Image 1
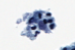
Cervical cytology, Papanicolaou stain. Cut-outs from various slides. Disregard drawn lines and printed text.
This shows polymorphonuclear neutrophil(s).
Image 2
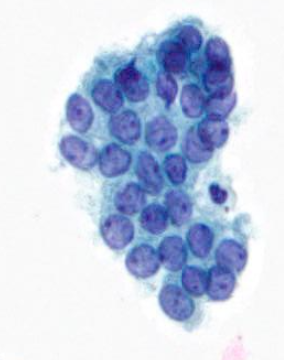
Read as endocervical glandular cell(s).
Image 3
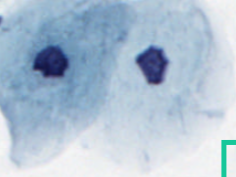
This shows superficial squamous cell(s).
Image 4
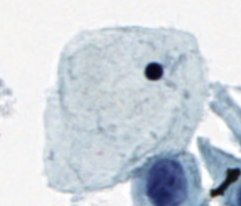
Seen here: superficial squamous cell(s) (category: normal cellular component).
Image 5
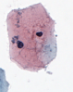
Superficial squamous cell(s). Category: normal cellular component.
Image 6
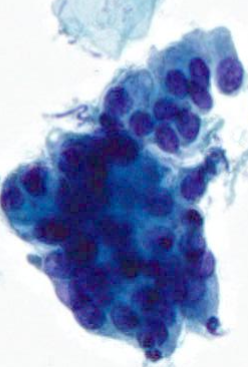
The finding here is endocervical glandular cell(s).